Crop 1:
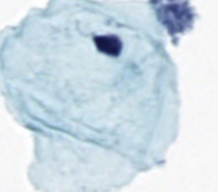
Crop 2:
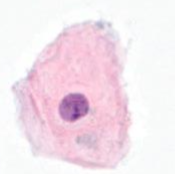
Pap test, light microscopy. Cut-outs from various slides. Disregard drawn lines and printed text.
Crop 1: superficial squamous cell(s)
Crop 2: keratotic change